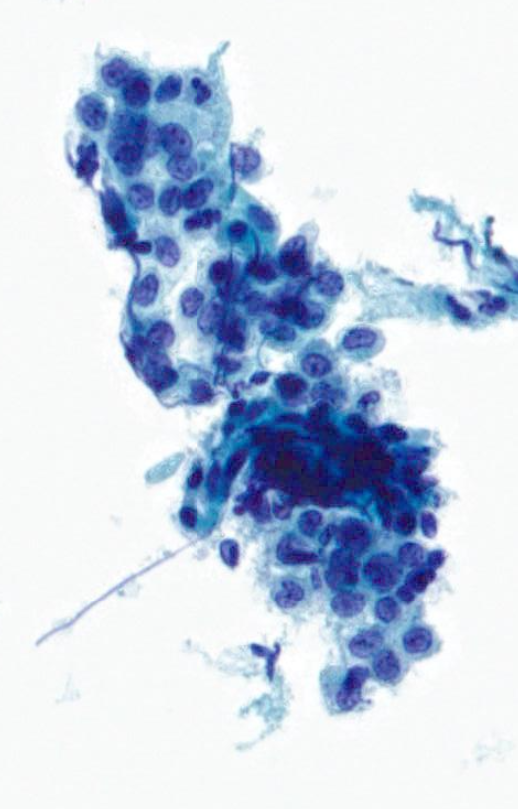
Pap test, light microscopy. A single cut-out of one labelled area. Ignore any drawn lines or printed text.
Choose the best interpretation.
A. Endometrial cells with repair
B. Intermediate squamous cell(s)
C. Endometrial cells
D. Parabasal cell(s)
D. Parabasal cell(s)